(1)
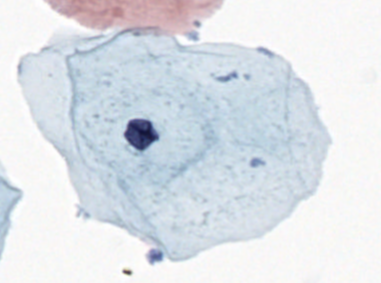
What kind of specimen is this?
Gynecologic cytology (Pap test).
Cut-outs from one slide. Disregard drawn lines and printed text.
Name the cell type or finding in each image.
Read as superficial squamous cell(s).
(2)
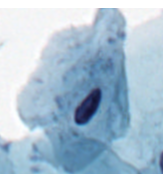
This shows superficial squamous cell(s).
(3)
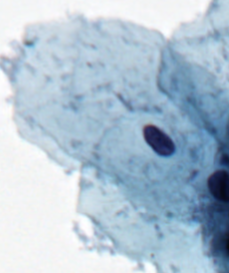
This shows intermediate squamous cell(s).
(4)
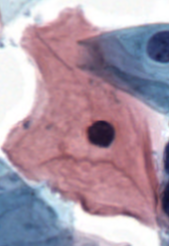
This shows superficial squamous cell(s).
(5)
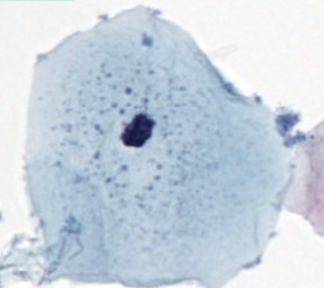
This shows superficial squamous cell(s).
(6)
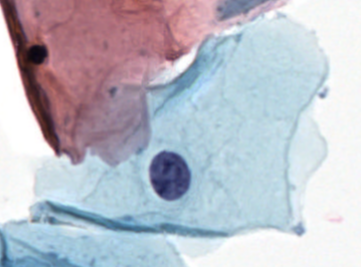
Intermediate squamous cell(s).